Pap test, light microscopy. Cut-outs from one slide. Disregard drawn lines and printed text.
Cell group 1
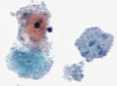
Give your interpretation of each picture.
Shift in flora suggestive of bacterial vaginosis.
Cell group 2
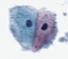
The finding here is shift in flora suggestive of bacterial vaginosis.
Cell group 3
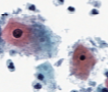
This shows shift in flora suggestive of bacterial vaginosis.